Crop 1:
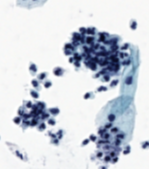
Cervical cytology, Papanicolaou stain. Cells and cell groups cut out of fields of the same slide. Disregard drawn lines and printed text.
Finding: polymorphonuclear neutrophil(s)
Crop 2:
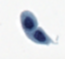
Finding: ASC-H
Category: epithelial cell abnormality, squamous
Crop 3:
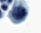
Finding: ASC-H
Category: epithelial cell abnormality, squamous
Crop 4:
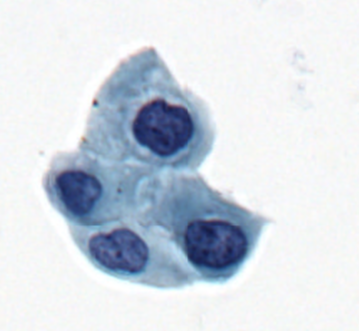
Finding: high-grade squamous intraepithelial lesion (HSIL)
Category: epithelial cell abnormality, squamous
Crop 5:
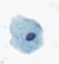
Finding: intermediate squamous cell(s)
Category: normal cellular component
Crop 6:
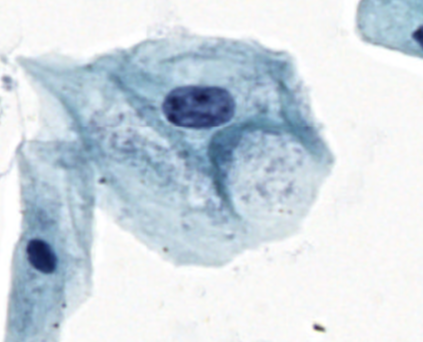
Finding: squamous cell(s) with repair
Category: non-neoplastic finding
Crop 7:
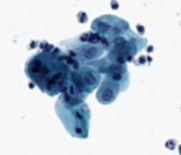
Finding: squamous cell(s) with repair
Category: non-neoplastic finding
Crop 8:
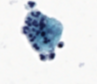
Finding: polymorphonuclear neutrophil(s)